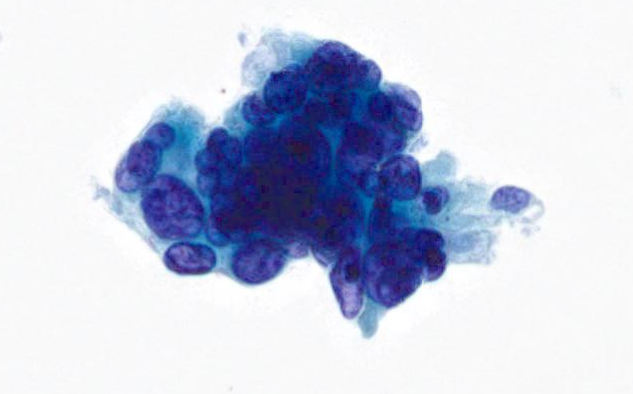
Pap test, light microscopy.
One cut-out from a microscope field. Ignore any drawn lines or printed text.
Finding: atypical endocervical cells, favor neoplastic
Category: epithelial cell abnormality, glandular